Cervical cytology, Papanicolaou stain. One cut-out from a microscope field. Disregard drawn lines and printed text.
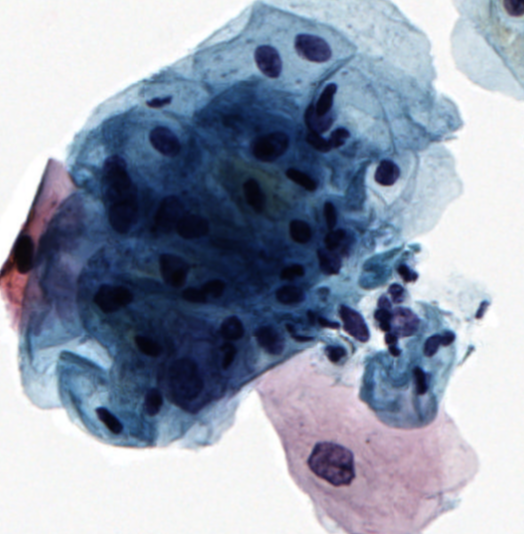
{"finding": "ASC-US", "category": "epithelial cell abnormality, squamous"}